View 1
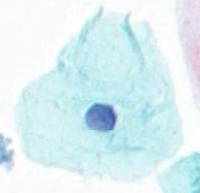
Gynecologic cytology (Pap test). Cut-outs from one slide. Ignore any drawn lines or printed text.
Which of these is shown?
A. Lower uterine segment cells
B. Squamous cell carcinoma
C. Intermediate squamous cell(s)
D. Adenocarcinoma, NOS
C. Intermediate squamous cell(s)
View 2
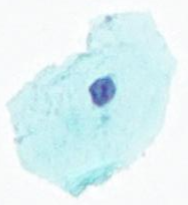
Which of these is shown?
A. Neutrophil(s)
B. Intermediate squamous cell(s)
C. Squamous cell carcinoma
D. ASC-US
B. Intermediate squamous cell(s)
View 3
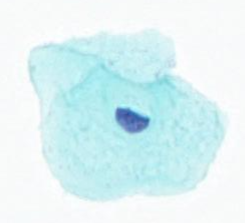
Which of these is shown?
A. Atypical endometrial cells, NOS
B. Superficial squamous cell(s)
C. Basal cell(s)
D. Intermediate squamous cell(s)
D. Intermediate squamous cell(s)